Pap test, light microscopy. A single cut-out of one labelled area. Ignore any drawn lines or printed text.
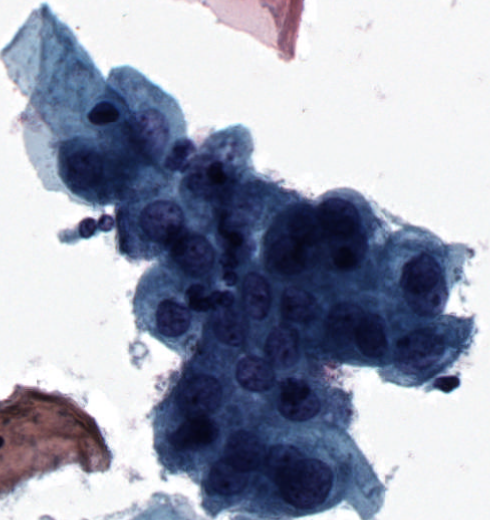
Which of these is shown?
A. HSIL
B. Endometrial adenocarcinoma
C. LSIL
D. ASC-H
D. ASC-H